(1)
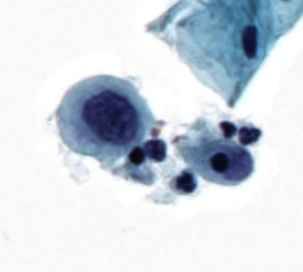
Pap test, light microscopy.
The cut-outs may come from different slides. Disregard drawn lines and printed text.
{"finding": "ASC-H", "category": "epithelial cell abnormality, squamous"}
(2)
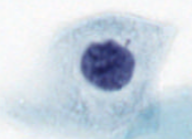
{"finding": "ASC-US", "category": "epithelial cell abnormality, squamous"}
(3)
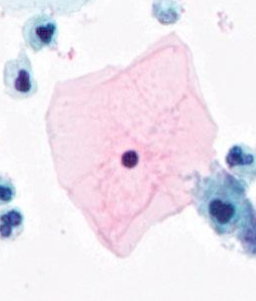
{"finding": "superficial squamous cell(s)", "category": "normal cellular component"}
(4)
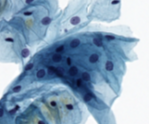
{"finding": "intermediate squamous cell(s)", "category": "normal cellular component"}
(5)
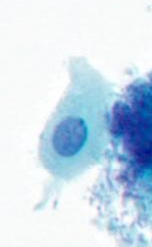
{"finding": "squamous metaplasia", "category": "non-neoplastic finding"}